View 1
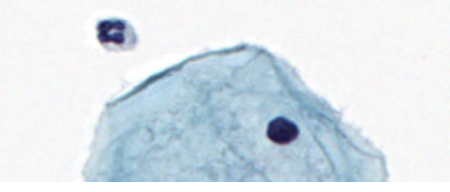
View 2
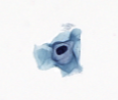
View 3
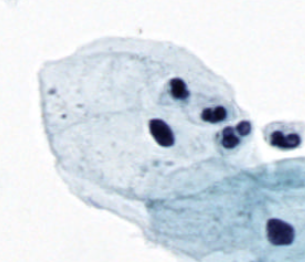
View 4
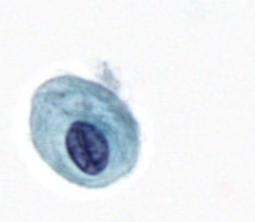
Papanicolaou-stained cervical cytology.
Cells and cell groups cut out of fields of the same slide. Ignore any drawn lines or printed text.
View 1: intermediate squamous cell(s)
View 2: LSIL
View 3: superficial squamous cell(s)
View 4: parabasal cell(s)